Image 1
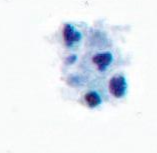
Cervical Pap test under the microscope.
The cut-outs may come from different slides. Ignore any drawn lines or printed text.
Interpretation: polymorphonuclear neutrophil(s).
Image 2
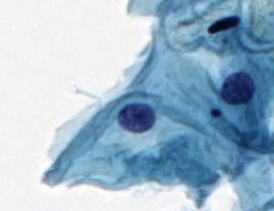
This shows intermediate squamous cell(s).
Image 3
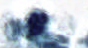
Interpretation: polymorphonuclear neutrophil(s).
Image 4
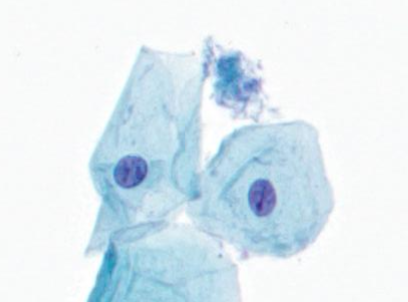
The finding here is intermediate squamous cell(s).
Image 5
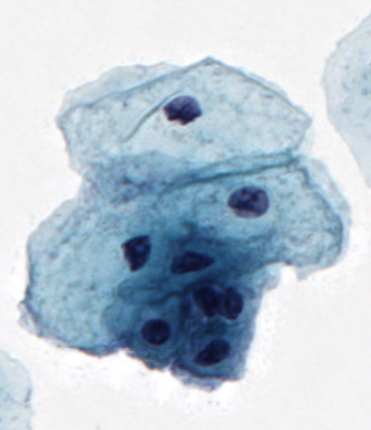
Intermediate squamous cell(s).